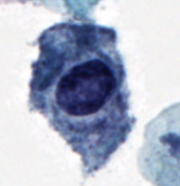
Pap test, light microscopy.
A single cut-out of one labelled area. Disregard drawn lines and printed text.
Finding: ASC-H
Category: epithelial cell abnormality, squamous